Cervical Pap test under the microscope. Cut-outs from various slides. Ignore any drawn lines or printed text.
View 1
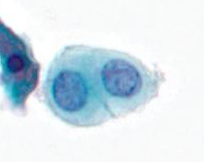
{"finding": "ASC-US", "category": "epithelial cell abnormality, squamous"}
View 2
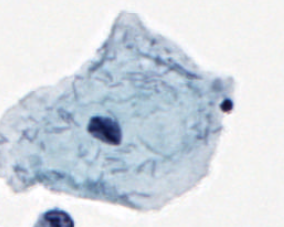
{"finding": "intermediate squamous cell(s)", "category": "normal cellular component"}
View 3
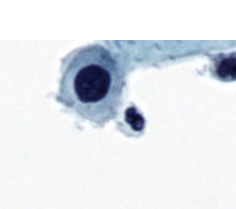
{"finding": "ASC-H", "category": "epithelial cell abnormality, squamous"}
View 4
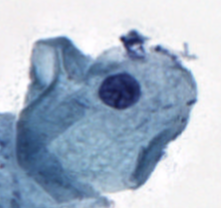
{"finding": "intermediate squamous cell(s)", "category": "normal cellular component"}
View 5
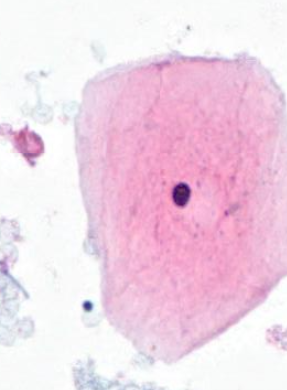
{"finding": "superficial squamous cell(s)", "category": "normal cellular component"}
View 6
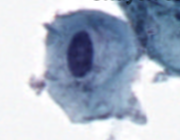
{"finding": "squamous metaplasia", "category": "non-neoplastic finding"}
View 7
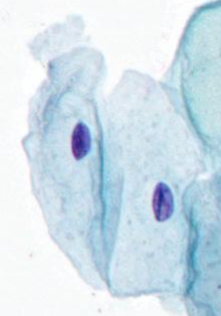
{"finding": "intermediate squamous cell(s)", "category": "normal cellular component"}
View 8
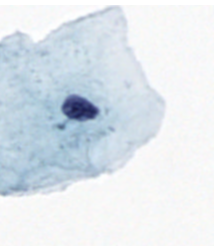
{"finding": "intermediate squamous cell(s)", "category": "normal cellular component"}